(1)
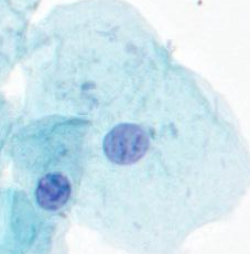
Papanicolaou-stained cervical cytology.
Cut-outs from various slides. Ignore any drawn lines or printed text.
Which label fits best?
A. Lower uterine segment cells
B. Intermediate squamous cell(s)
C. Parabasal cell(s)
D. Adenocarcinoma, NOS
B. Intermediate squamous cell(s)
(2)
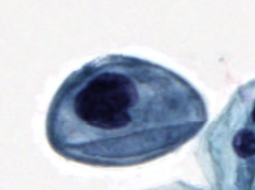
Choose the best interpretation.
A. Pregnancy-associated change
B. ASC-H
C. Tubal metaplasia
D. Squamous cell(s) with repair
B. ASC-H
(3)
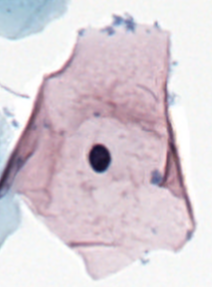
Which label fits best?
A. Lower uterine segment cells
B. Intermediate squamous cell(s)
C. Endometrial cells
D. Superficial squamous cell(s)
D. Superficial squamous cell(s)